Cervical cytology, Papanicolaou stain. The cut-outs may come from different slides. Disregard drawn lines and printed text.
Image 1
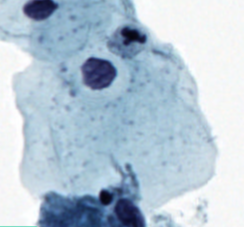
Intermediate squamous cell(s).
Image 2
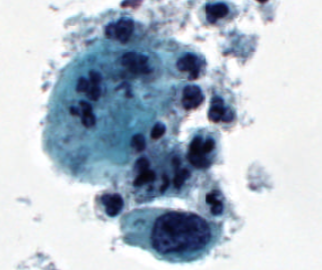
Read as high-grade squamous intraepithelial lesion (HSIL).
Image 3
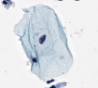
The finding here is intermediate squamous cell(s).
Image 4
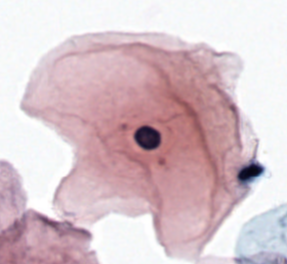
Superficial squamous cell(s). Category: normal cellular component.